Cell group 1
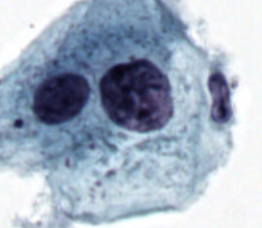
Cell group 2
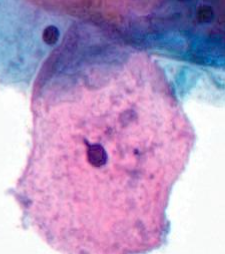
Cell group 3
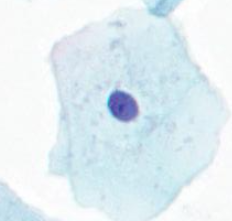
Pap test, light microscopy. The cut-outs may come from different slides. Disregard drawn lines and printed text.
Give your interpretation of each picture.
Cell group 1: low-grade squamous intraepithelial lesion (LSIL)
Cell group 2: shift in flora suggestive of bacterial vaginosis
Cell group 3: intermediate squamous cell(s)